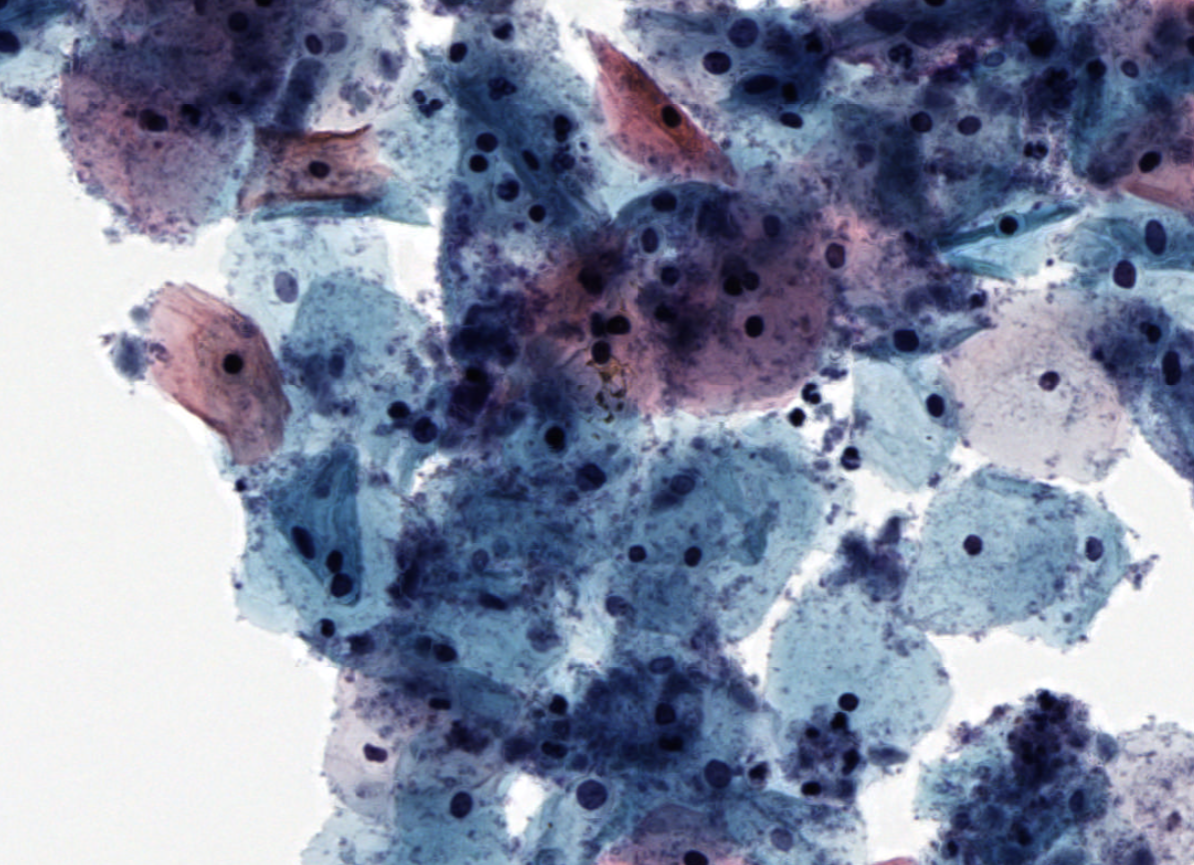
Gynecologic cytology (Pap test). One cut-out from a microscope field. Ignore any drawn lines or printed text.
Finding: Gardnerella vaginalis (shift in flora suggestive of bacterial vaginosis)
Category: organism